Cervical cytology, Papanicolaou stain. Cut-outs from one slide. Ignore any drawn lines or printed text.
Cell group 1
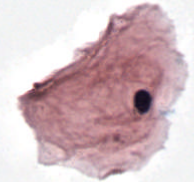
Superficial squamous cell(s). Category: normal cellular component.
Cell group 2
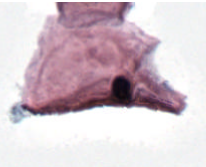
Superficial squamous cell(s). Category: normal cellular component.
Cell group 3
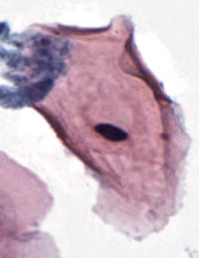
Seen here: superficial squamous cell(s) (category: normal cellular component).
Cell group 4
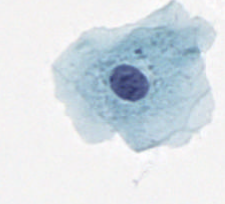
Read as intermediate squamous cell(s).
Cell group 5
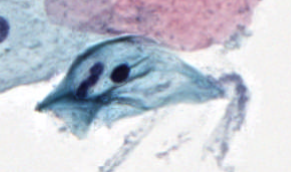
This shows superficial squamous cell(s).